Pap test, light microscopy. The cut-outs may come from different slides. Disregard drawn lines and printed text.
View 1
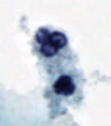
This shows polymorphonuclear neutrophil(s).
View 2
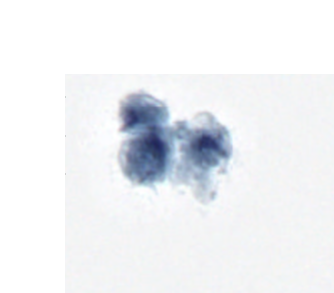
Read as Trichomonas vaginalis.
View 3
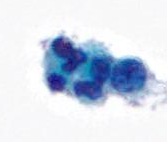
Interpretation: HSIL.
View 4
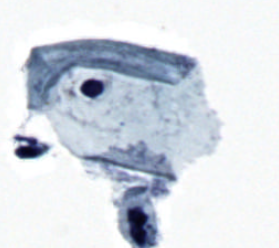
Superficial squamous cell(s). Category: normal cellular component.